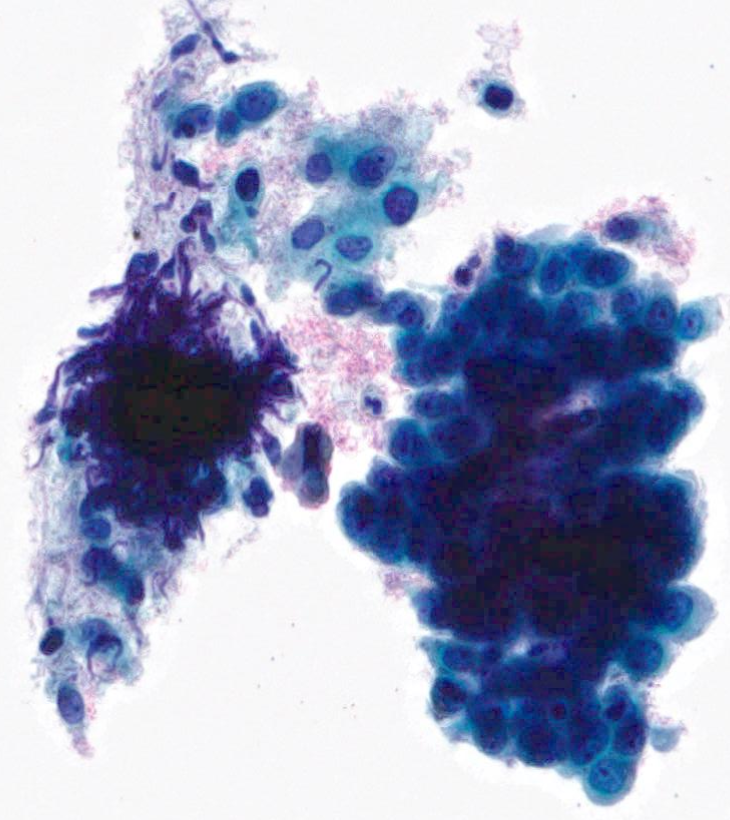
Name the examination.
Pap test, light microscopy.
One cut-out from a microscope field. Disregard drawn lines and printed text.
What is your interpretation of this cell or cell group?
Interpretation: high-grade squamous intraepithelial lesion (HSIL).